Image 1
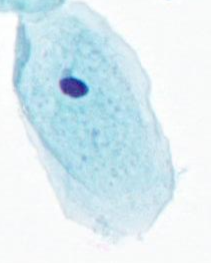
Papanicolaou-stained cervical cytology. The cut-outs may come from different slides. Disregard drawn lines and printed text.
Intermediate squamous cell(s).
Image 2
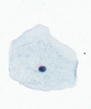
The finding here is superficial squamous cell(s).
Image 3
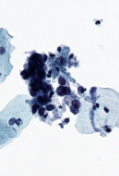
Seen here: ASC-H (category: epithelial cell abnormality, squamous).
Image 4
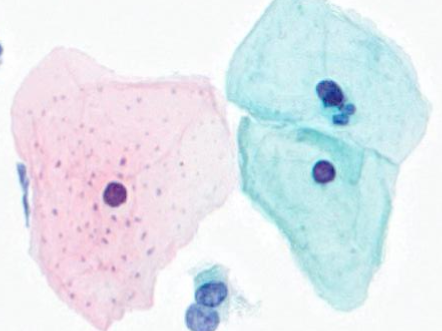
Read as superficial squamous cell(s).